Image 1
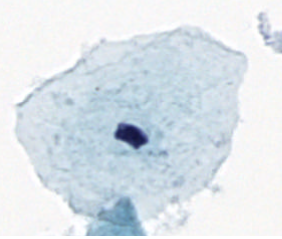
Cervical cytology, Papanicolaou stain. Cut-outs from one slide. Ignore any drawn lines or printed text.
{"finding": "superficial squamous cell(s)", "category": "normal cellular component"}
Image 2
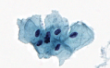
{"finding": "intermediate squamous cell(s)", "category": "normal cellular component"}